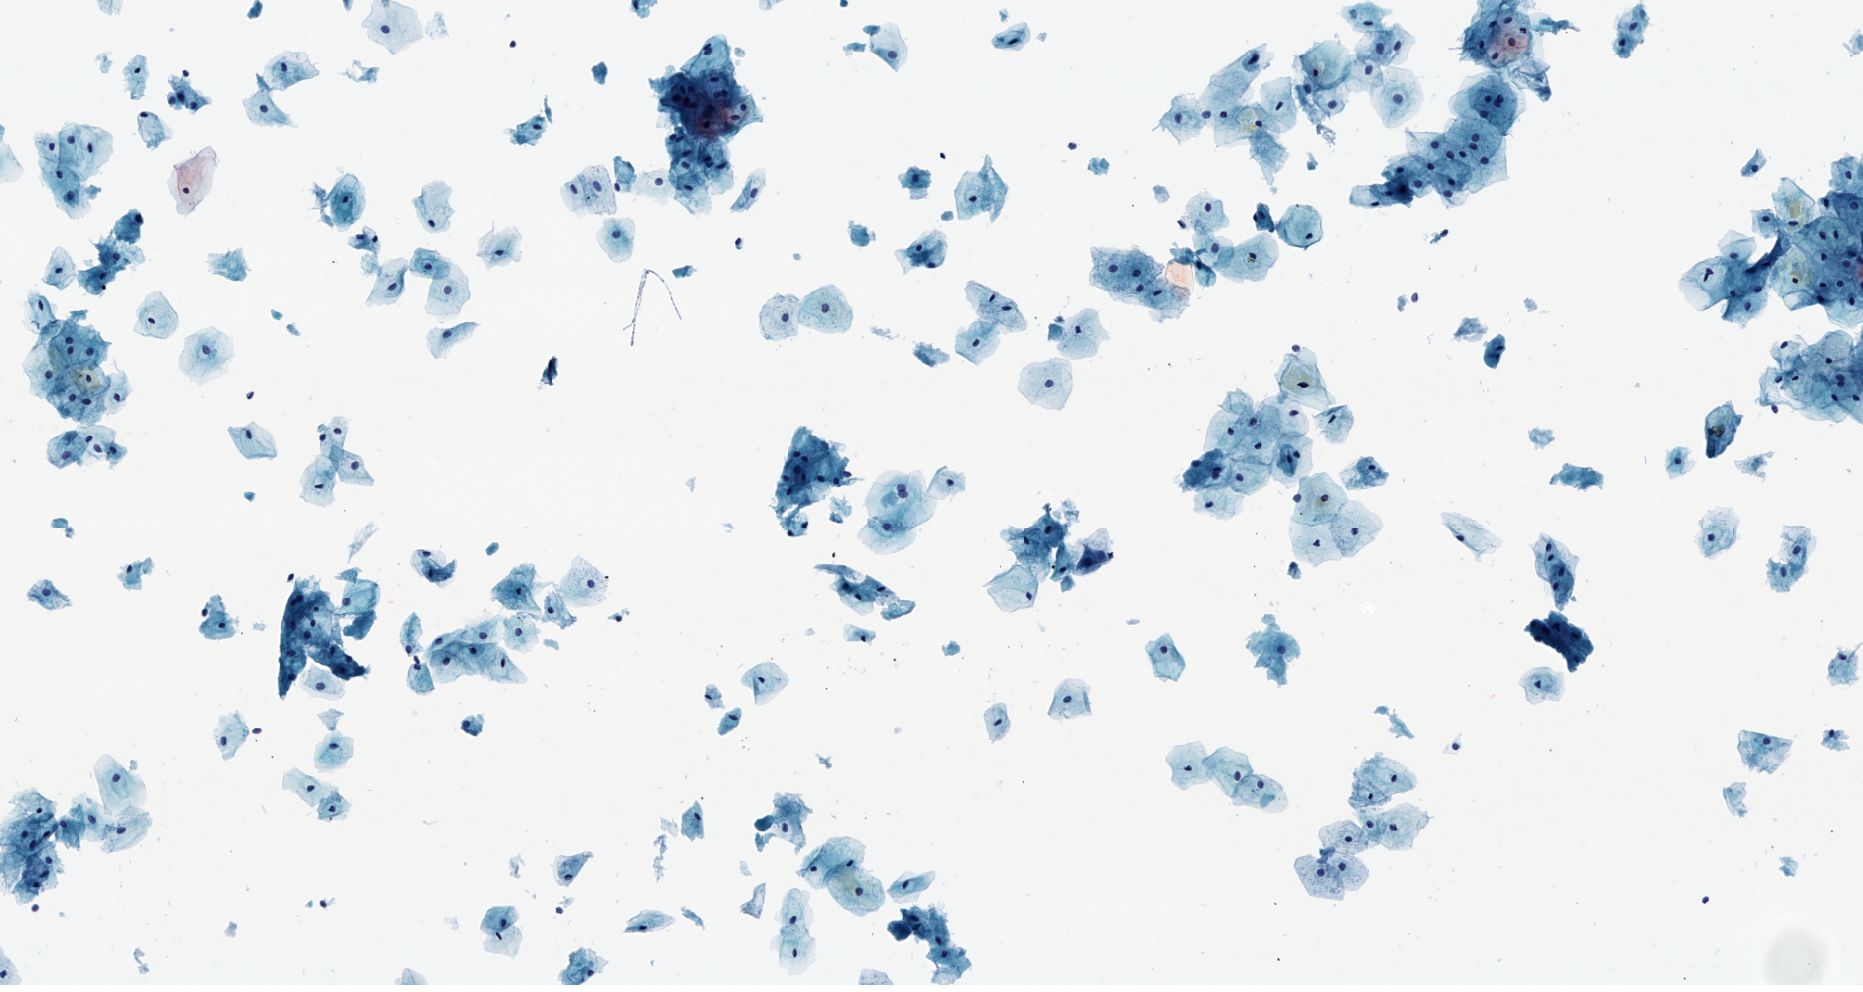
Cervical Pap test under the microscope.
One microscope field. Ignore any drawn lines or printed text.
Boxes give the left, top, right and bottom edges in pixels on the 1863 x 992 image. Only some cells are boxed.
Fungal organisms morphologically consistent with Candida spp. at left=605, top=250, right=694, bottom=369
Intermediate squamous cell(s) at left=751, top=279, right=867, bottom=353
Superficial squamous cell(s) at left=1271, top=460, right=1399, bottom=582